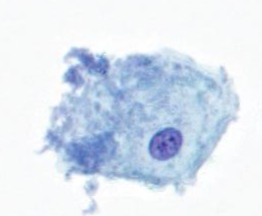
Gynecologic cytology (Pap test).
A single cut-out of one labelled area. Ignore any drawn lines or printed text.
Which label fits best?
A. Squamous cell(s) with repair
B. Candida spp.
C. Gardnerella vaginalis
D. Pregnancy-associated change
C. Gardnerella vaginalis